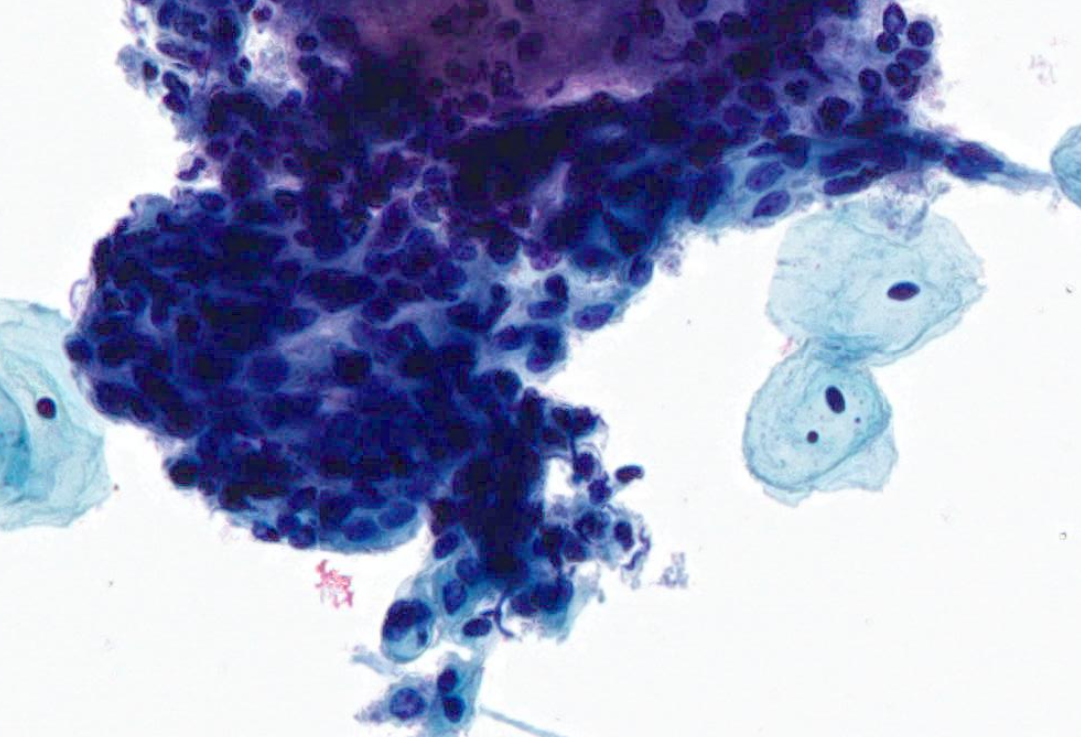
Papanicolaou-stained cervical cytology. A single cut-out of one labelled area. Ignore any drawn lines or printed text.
Seen here: endocervical cell(s) (category: normal cellular component).